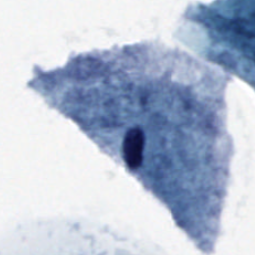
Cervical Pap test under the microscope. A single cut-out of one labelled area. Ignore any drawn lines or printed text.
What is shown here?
Interpretation: Gardnerella vaginalis.